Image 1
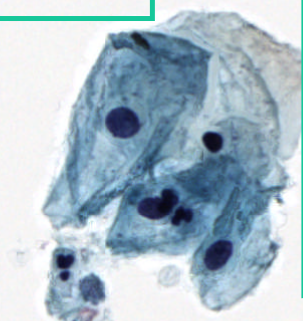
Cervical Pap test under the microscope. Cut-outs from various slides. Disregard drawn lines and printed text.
Finding: intermediate squamous cell(s)
Category: normal cellular component
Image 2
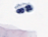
Finding: polymorphonuclear neutrophil(s)
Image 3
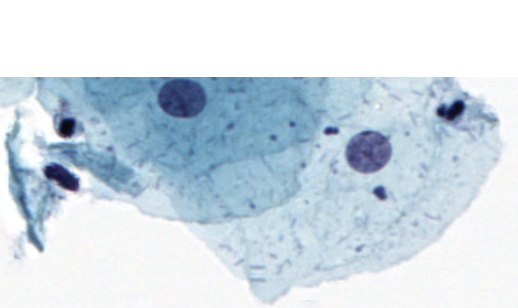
Finding: intermediate squamous cell(s)
Category: normal cellular component
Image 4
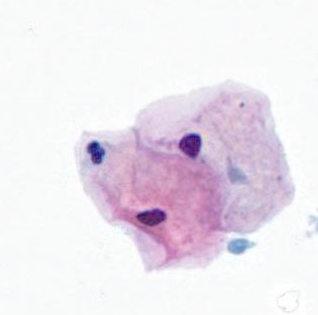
Finding: superficial squamous cell(s)
Category: normal cellular component
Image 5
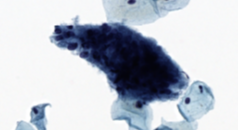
Finding: endocervical cell(s)
Category: normal cellular component
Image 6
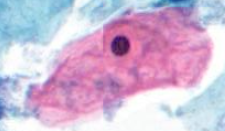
Finding: superficial squamous cell(s)
Category: normal cellular component
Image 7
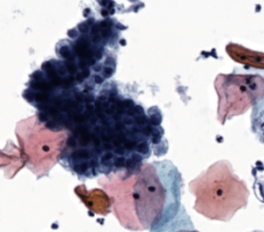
Finding: endocervical cell(s)
Category: normal cellular component
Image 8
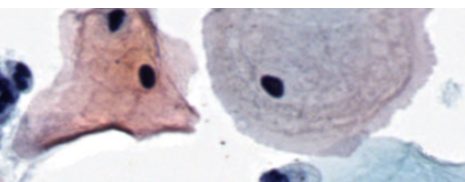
Finding: superficial squamous cell(s)
Category: normal cellular component